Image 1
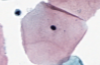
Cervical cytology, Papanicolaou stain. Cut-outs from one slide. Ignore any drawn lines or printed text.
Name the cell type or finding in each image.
Superficial squamous cell(s). Category: normal cellular component.
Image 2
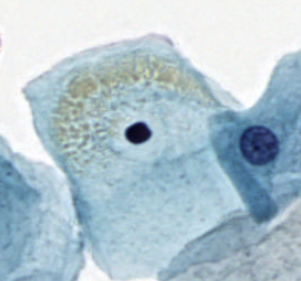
Seen here: superficial squamous cell(s) (category: normal cellular component).
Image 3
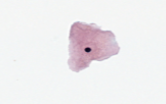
Superficial squamous cell(s). Category: normal cellular component.
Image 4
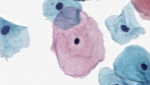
This shows superficial squamous cell(s).
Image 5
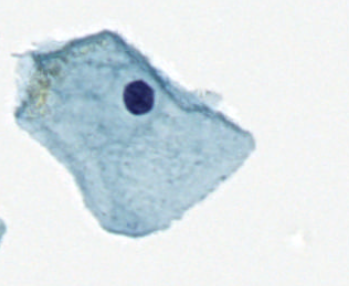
Read as intermediate squamous cell(s).
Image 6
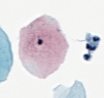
Seen here: superficial squamous cell(s) (category: normal cellular component).